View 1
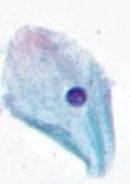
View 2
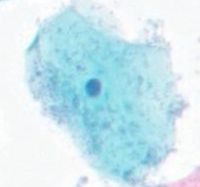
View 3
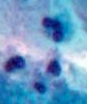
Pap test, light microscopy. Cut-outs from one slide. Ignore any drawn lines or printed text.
View 1: superficial squamous cell(s)
View 2: superficial squamous cell(s)
View 3: polymorphonuclear neutrophil(s)